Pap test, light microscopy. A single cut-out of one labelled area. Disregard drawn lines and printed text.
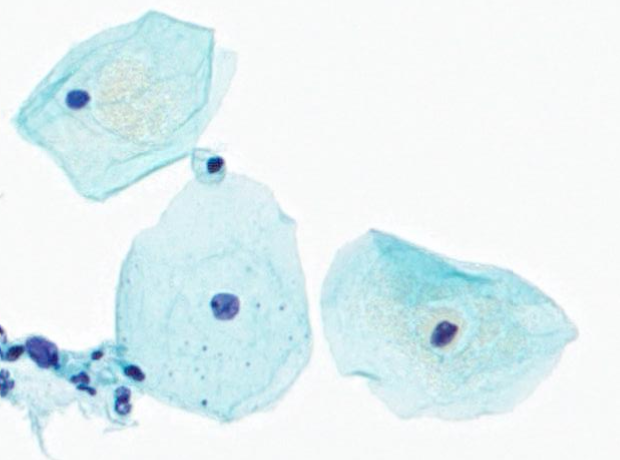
Seen here: intermediate squamous cell(s) (category: normal cellular component).